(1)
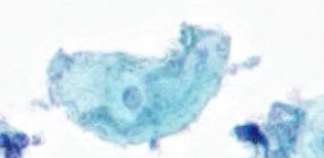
Pap test, light microscopy.
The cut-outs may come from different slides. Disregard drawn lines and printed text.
Shift in flora suggestive of bacterial vaginosis.
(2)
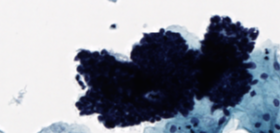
Endocervical cell(s). Category: normal cellular component.
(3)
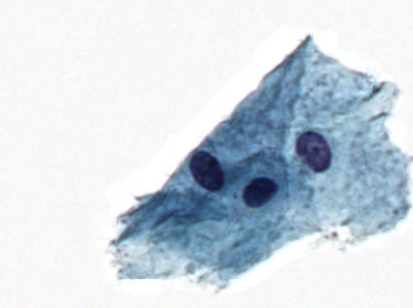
Seen here: intermediate squamous cell(s) (category: normal cellular component).
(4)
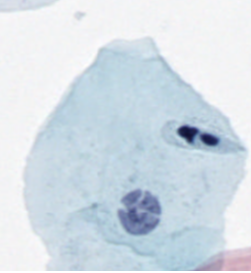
Read as intermediate squamous cell(s).
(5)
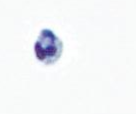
Polymorphonuclear neutrophil(s).